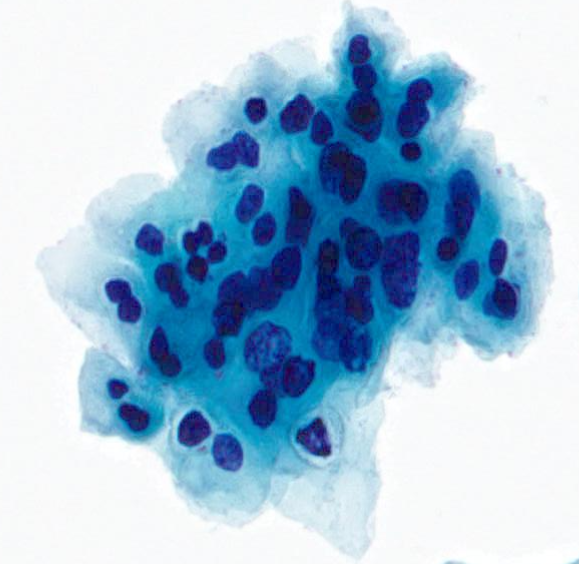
Pap test, light microscopy.
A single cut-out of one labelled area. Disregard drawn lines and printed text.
ASC-H. Category: epithelial cell abnormality, squamous.